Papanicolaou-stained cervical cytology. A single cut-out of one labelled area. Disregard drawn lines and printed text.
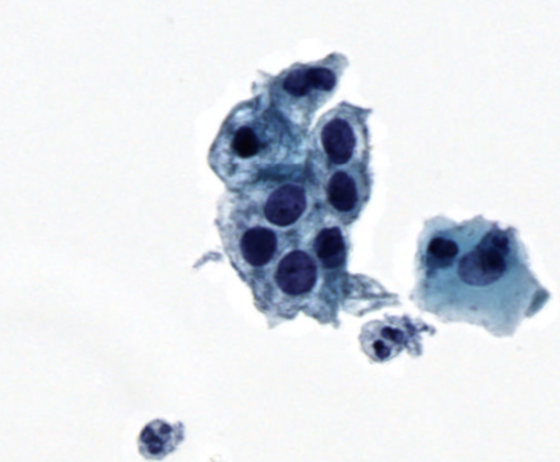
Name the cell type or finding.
This shows atypical squamous cells, cannot exclude HSIL (ASC-H).